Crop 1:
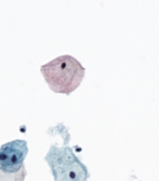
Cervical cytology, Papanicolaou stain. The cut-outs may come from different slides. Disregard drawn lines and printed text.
{"finding": "superficial squamous cell(s)", "category": "normal cellular component"}
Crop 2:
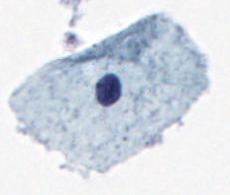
{"finding": "intermediate squamous cell(s)", "category": "normal cellular component"}
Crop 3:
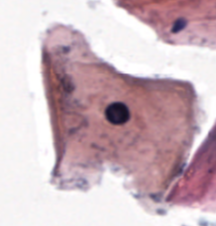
{"finding": "superficial squamous cell(s)", "category": "normal cellular component"}